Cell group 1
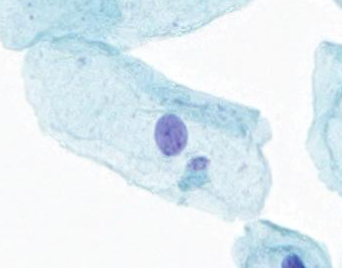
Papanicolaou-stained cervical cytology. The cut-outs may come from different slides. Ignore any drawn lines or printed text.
Seen here: intermediate squamous cell(s) (category: normal cellular component).
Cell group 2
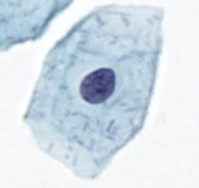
Read as intermediate squamous cell(s).
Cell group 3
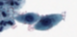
Squamous metaplasia.
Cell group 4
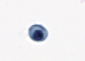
Atypical squamous cells, cannot exclude HSIL (ASC-H). Category: epithelial cell abnormality, squamous.
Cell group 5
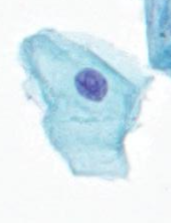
The finding here is intermediate squamous cell(s).
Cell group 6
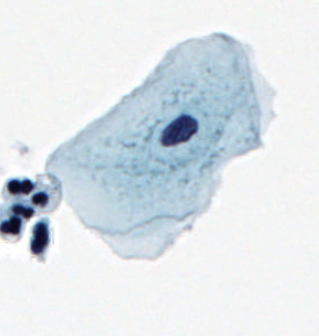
Intermediate squamous cell(s).
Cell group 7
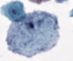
Interpretation: Gardnerella vaginalis (shift in flora suggestive of bacterial vaginosis).
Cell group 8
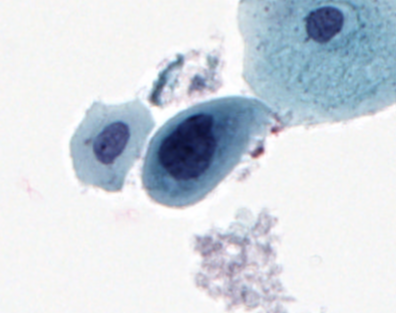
Read as high-grade squamous intraepithelial lesion (HSIL).